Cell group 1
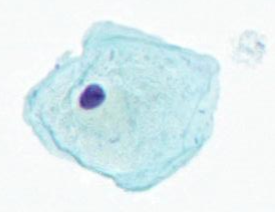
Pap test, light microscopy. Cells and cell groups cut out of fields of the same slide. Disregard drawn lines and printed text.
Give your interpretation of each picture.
Seen here: superficial squamous cell(s) (category: normal cellular component).
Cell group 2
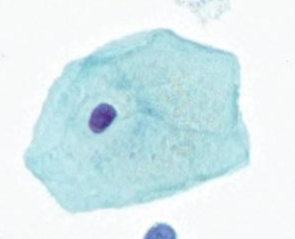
Read as superficial squamous cell(s).
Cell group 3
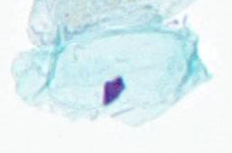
This shows superficial squamous cell(s).
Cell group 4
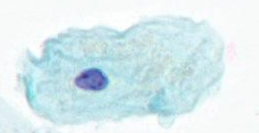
The finding here is intermediate squamous cell(s).
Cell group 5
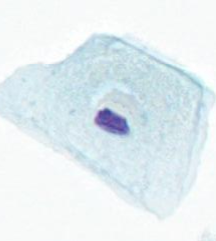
Seen here: superficial squamous cell(s) (category: normal cellular component).